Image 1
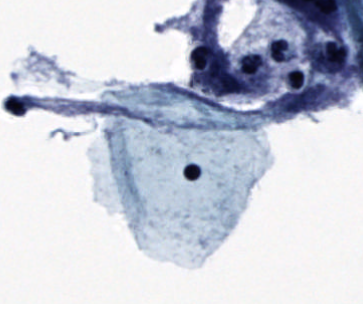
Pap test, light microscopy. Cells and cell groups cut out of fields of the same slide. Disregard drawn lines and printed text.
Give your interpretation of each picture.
This shows superficial squamous cell(s).
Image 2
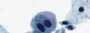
The finding here is parabasal cell(s).